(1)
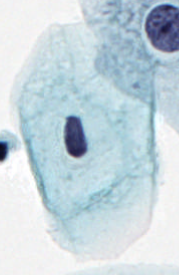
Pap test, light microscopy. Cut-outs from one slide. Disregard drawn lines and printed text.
Intermediate squamous cell(s). Category: normal cellular component.
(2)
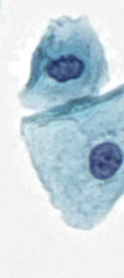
The finding here is intermediate squamous cell(s).
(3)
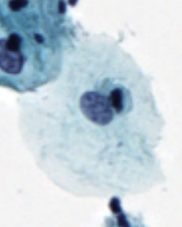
Read as intermediate squamous cell(s).